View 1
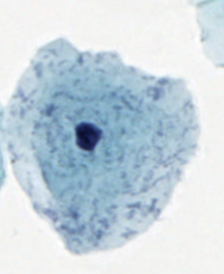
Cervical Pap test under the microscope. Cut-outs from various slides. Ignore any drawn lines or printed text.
Intermediate squamous cell(s). Category: normal cellular component.
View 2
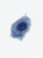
Parabasal cell(s). Category: normal cellular component.